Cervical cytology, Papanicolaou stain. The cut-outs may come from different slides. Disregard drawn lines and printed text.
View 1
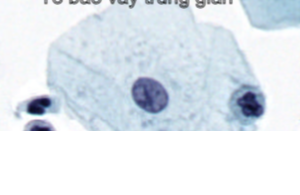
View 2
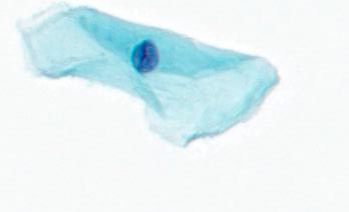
View 1: intermediate squamous cell(s)
View 2: intermediate squamous cell(s)